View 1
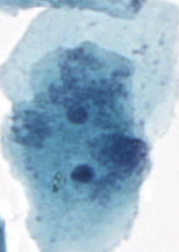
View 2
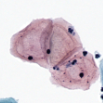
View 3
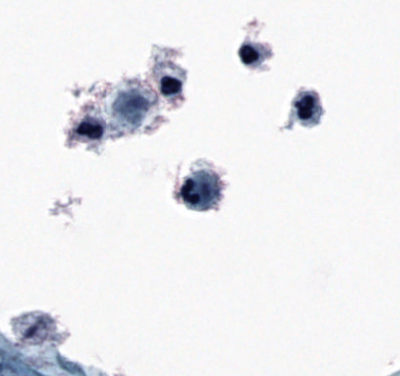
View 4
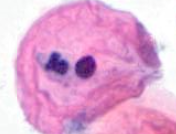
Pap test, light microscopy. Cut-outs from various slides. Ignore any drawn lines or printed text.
View 1: Gardnerella vaginalis (shift in flora suggestive of bacterial vaginosis)
View 2: superficial squamous cell(s)
View 3: Trichomonas vaginalis
View 4: superficial squamous cell(s)